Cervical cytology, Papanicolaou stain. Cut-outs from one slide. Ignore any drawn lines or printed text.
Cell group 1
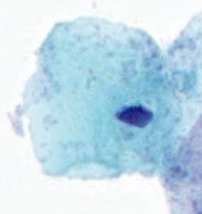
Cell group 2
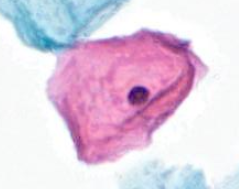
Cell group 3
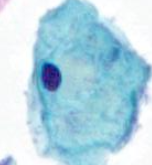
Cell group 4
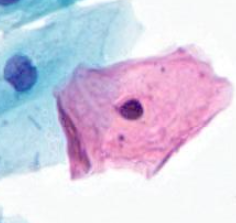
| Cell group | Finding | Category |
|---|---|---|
| 1 | superficial squamous cell(s) | normal cellular component |
| 2 | superficial squamous cell(s) | normal cellular component |
| 3 | superficial squamous cell(s) | normal cellular component |
| 4 | superficial squamous cell(s) | normal cellular component |